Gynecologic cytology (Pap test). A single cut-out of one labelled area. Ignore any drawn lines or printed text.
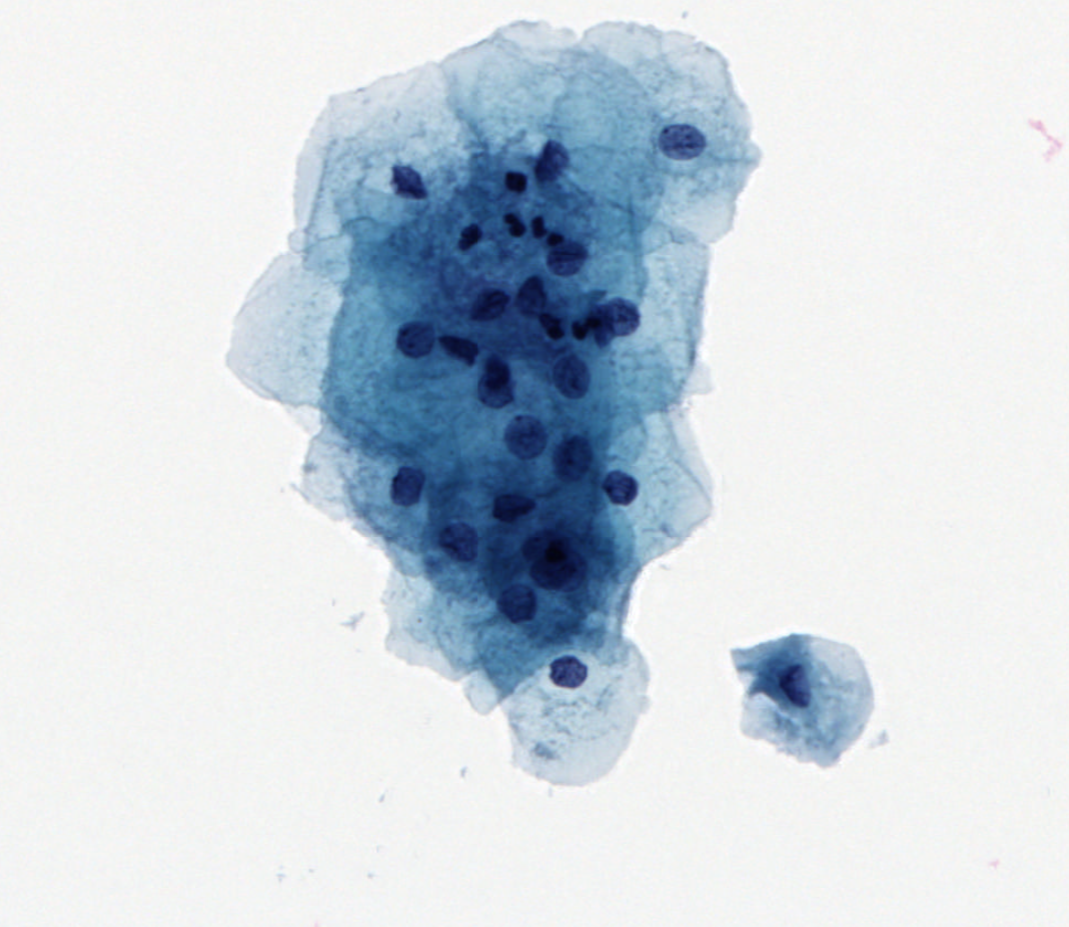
This shows intermediate squamous cell(s).